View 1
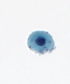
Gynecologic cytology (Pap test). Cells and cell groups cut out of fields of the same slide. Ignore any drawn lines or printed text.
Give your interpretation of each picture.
Seen here: parabasal cell(s) (category: normal cellular component).
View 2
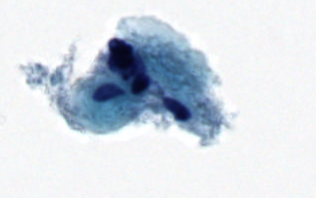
Seen here: intermediate squamous cell(s) (category: normal cellular component).
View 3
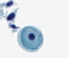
Parabasal cell(s). Category: normal cellular component.
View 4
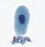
Seen here: parabasal cell(s) (category: normal cellular component).
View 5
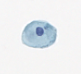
This shows parabasal cell(s).
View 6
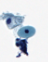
Parabasal cell(s). Category: normal cellular component.